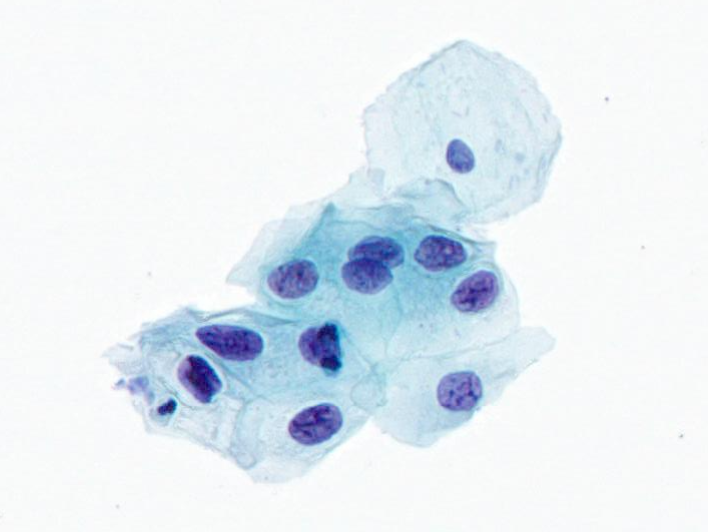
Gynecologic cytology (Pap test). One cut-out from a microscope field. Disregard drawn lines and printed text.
The finding here is low-grade squamous intraepithelial lesion (LSIL).